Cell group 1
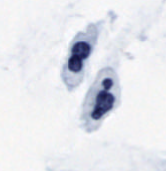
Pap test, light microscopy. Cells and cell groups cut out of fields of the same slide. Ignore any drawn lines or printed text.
Polymorphonuclear neutrophil(s).
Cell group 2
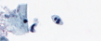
Polymorphonuclear neutrophil(s).
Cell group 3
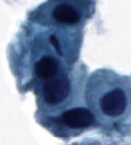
The finding here is squamous metaplasia.
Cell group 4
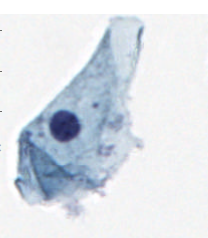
Intermediate squamous cell(s).
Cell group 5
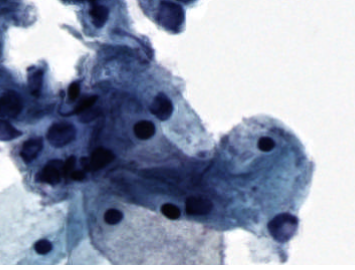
Interpretation: shift in flora suggestive of bacterial vaginosis.
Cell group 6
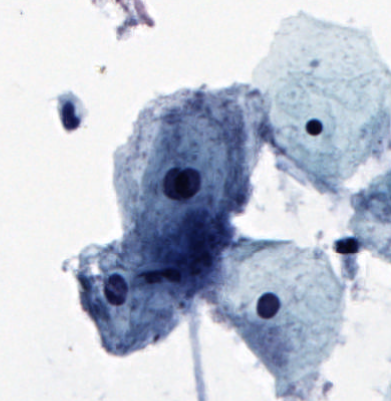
Interpretation: intermediate squamous cell(s).
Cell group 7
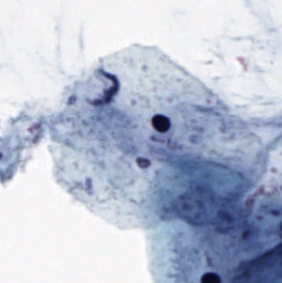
Superficial squamous cell(s). Category: normal cellular component.
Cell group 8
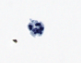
Read as polymorphonuclear neutrophil(s).